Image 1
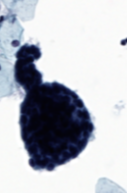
Pap test, light microscopy.
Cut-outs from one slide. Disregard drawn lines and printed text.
{"finding": "endometrial cells"}
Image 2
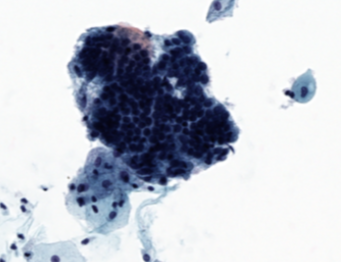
{"finding": "endocervical cell(s)", "category": "normal cellular component"}
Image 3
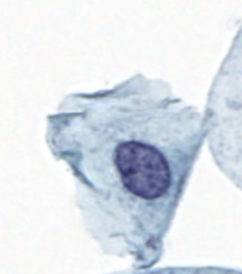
{"finding": "ASC-US", "category": "epithelial cell abnormality, squamous"}
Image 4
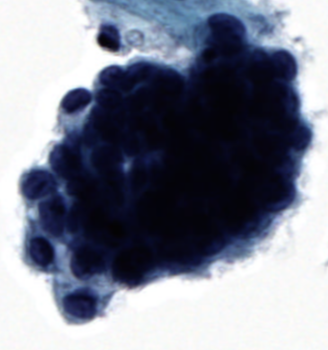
{"finding": "endometrial cells"}
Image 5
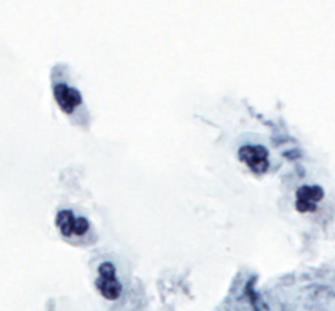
{"finding": "neutrophil(s)"}
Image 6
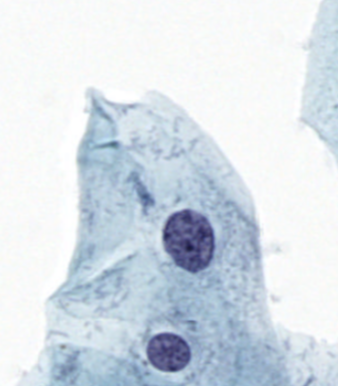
{"finding": "Gardnerella vaginalis", "category": "organism"}
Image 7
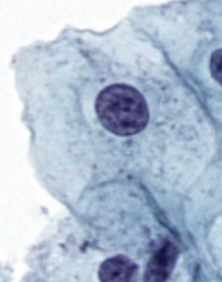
{"finding": "ASC-US", "category": "epithelial cell abnormality, squamous"}
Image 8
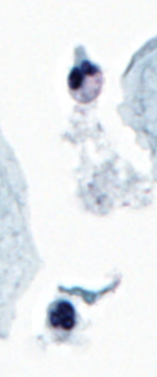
{"finding": "neutrophil(s)"}